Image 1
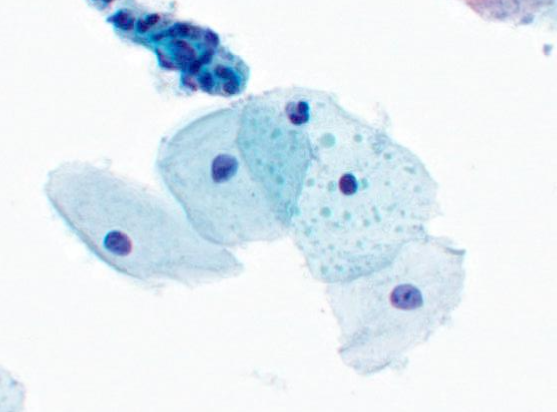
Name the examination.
Pap test, light microscopy.
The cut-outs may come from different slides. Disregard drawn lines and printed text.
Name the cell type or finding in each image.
Seen here: intermediate squamous cell(s) (category: normal cellular component).
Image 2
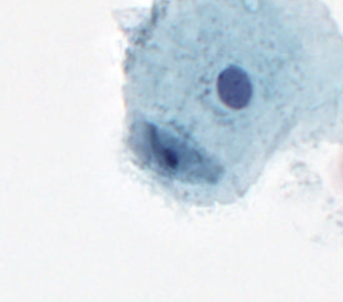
Interpretation: Trichomonas vaginalis.